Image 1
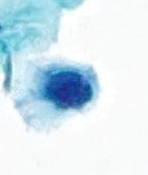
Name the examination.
Gynecologic cytology (Pap test).
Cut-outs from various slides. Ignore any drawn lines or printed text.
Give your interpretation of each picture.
The finding here is ASC-US.
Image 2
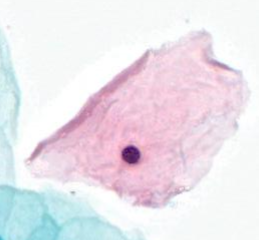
Superficial squamous cell(s).
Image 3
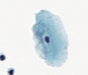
The finding here is superficial squamous cell(s).
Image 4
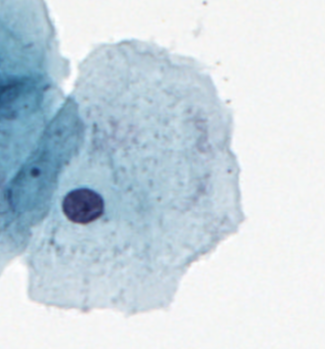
Interpretation: intermediate squamous cell(s).